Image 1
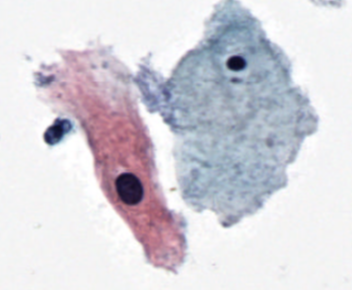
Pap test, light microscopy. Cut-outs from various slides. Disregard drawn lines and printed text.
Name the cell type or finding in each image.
ASC-US.
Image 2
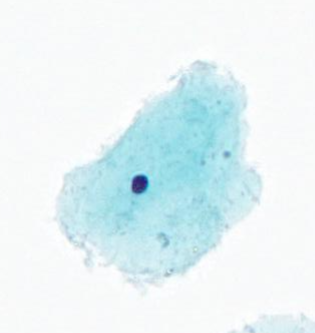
Superficial squamous cell(s). Category: normal cellular component.
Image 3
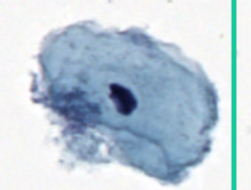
This shows superficial squamous cell(s).
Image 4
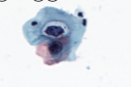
Low-grade squamous intraepithelial lesion (LSIL). Category: epithelial cell abnormality, squamous.